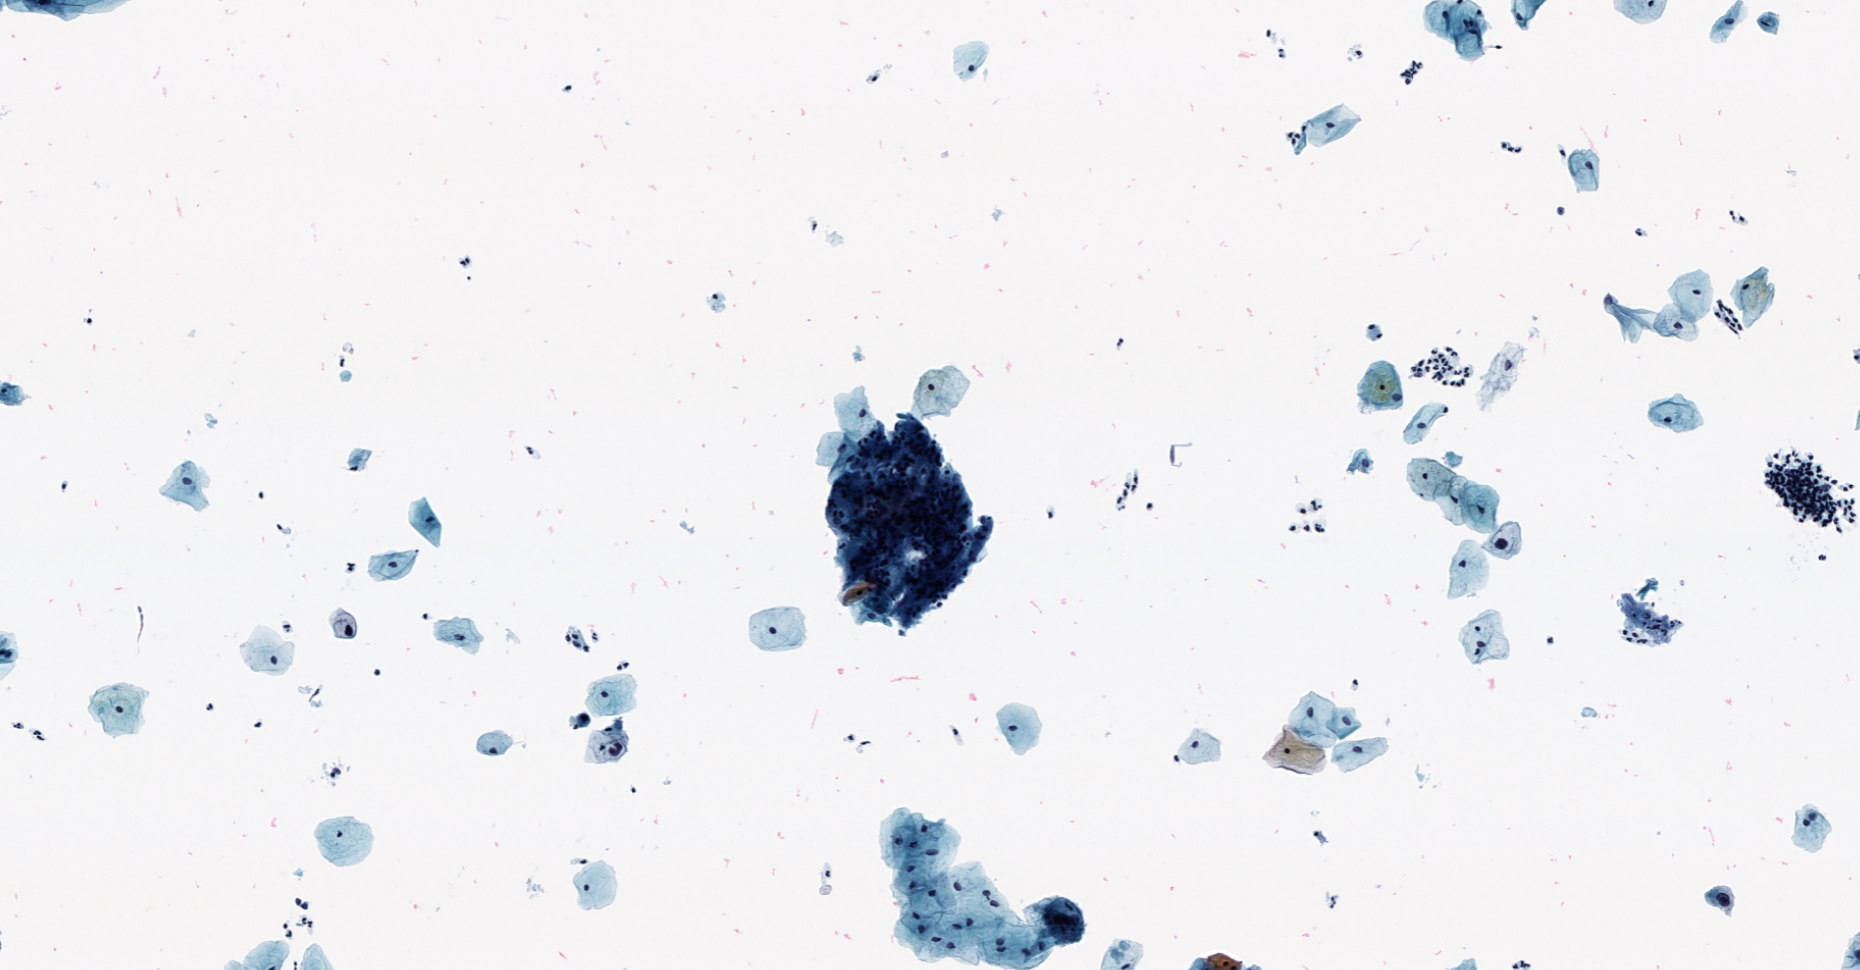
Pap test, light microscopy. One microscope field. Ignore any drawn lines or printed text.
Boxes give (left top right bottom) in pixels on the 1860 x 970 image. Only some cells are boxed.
1. ASC-H: (774 396 1036 652)